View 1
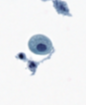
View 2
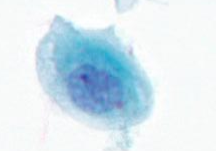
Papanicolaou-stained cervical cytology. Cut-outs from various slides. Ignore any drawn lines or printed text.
View 1: squamous metaplasia
View 2: squamous metaplasia